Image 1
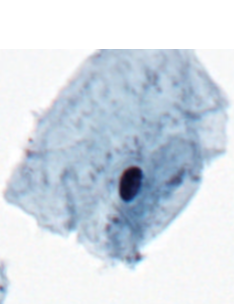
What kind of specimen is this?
Cervical cytology, Papanicolaou stain.
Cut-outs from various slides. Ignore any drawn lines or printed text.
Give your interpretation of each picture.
Read as intermediate squamous cell(s).
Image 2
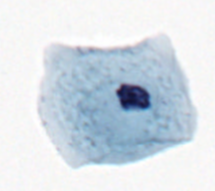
Seen here: superficial squamous cell(s) (category: normal cellular component).
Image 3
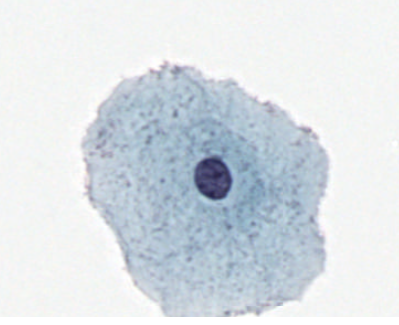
Intermediate squamous cell(s). Category: normal cellular component.
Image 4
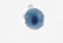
The finding here is parabasal cell(s).
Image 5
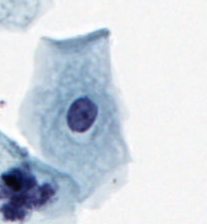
This shows intermediate squamous cell(s).